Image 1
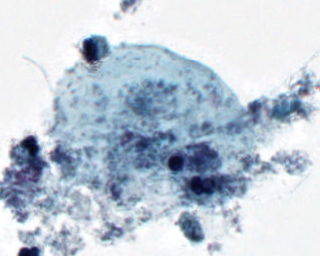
Pap test, light microscopy.
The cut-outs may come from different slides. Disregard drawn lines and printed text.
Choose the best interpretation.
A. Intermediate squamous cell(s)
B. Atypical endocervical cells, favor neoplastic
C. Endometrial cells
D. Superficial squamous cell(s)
D. Superficial squamous cell(s)
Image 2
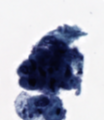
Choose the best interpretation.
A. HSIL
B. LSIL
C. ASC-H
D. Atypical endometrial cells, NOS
C. ASC-H
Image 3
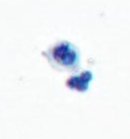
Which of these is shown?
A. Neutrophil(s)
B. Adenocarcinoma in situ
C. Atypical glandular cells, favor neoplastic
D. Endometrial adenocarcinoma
A. Neutrophil(s)